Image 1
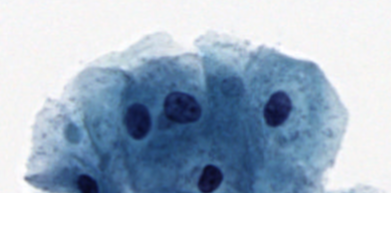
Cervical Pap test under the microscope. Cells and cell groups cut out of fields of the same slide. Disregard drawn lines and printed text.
Intermediate squamous cell(s). Category: normal cellular component.
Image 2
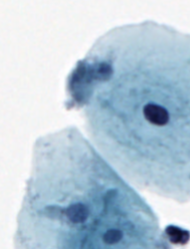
Read as intermediate squamous cell(s).
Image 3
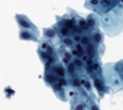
Squamous metaplasia. Category: non-neoplastic finding.
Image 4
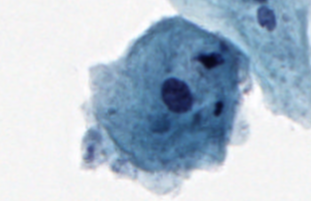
The finding here is squamous metaplasia.
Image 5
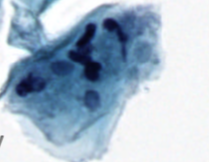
Seen here: intermediate squamous cell(s) (category: normal cellular component).
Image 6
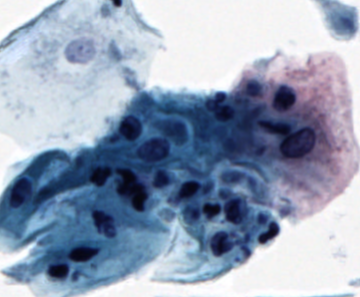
This shows squamous cell(s) with repair.
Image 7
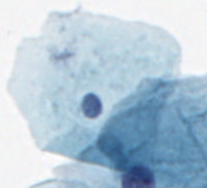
Intermediate squamous cell(s).
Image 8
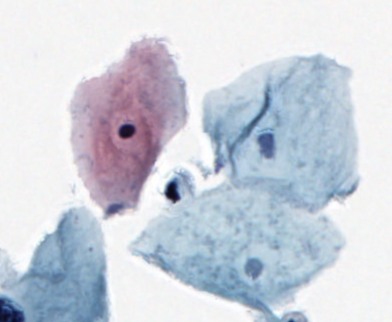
Superficial squamous cell(s). Category: normal cellular component.